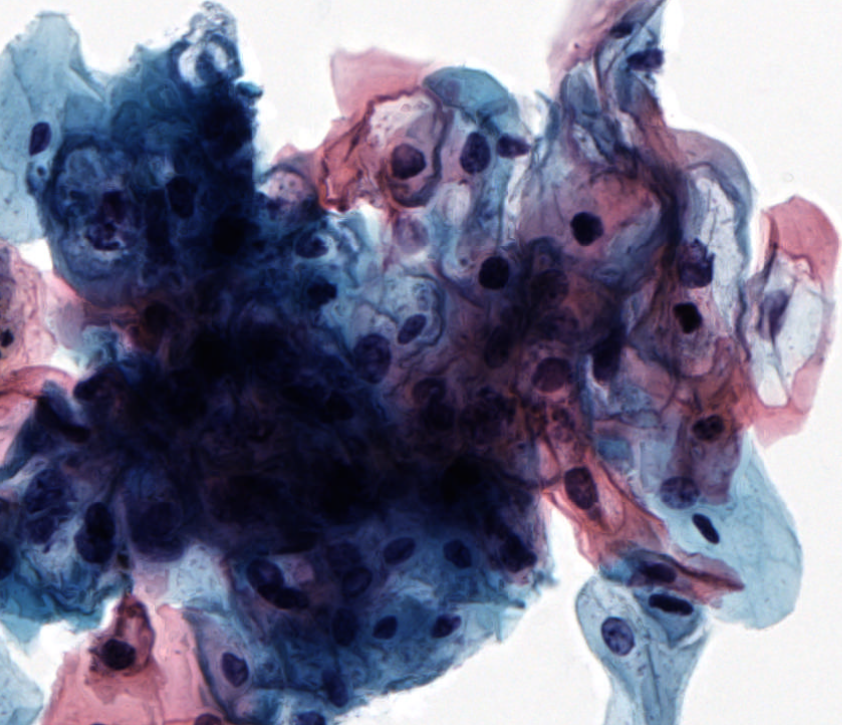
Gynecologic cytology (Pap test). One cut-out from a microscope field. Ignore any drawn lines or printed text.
Low-grade squamous intraepithelial lesion (LSIL). Category: epithelial cell abnormality, squamous.